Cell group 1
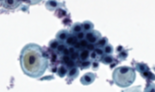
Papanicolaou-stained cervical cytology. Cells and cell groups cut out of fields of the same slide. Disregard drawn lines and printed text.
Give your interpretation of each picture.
Interpretation: atypical squamous cells, cannot exclude HSIL (ASC-H).
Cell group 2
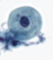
The finding here is parabasal cell(s).
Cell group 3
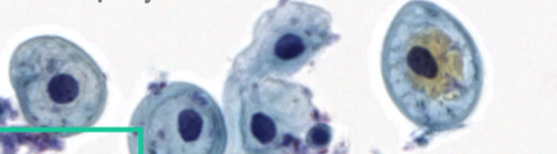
This shows parabasal cell(s).
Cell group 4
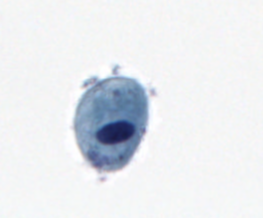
Seen here: parabasal cell(s) (category: normal cellular component).
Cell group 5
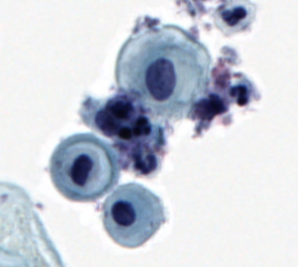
Seen here: parabasal cell(s) (category: normal cellular component).
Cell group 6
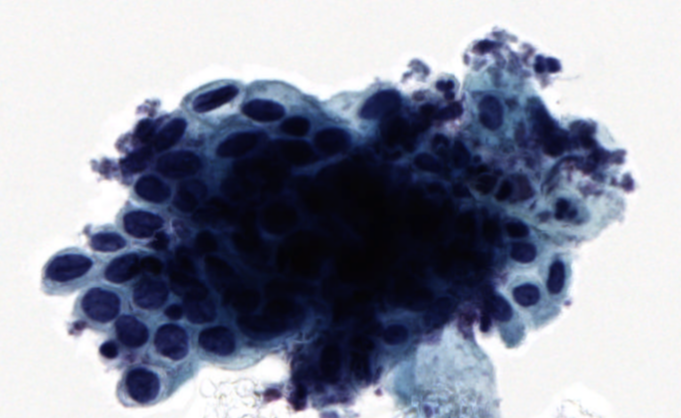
HSIL. Category: epithelial cell abnormality, squamous.
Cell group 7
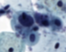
This shows HSIL.
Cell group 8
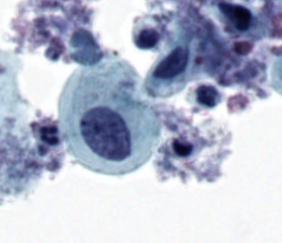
This shows HSIL.